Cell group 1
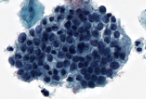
Gynecologic cytology (Pap test).
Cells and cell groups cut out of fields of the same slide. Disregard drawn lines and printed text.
{"finding": "endocervical cell(s)", "category": "normal cellular component"}
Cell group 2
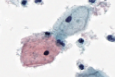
{"finding": "superficial squamous cell(s)", "category": "normal cellular component"}
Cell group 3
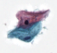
{"finding": "superficial squamous cell(s)", "category": "normal cellular component"}